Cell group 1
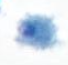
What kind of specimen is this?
Pap test, light microscopy.
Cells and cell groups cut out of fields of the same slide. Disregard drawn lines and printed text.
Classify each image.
The finding here is Trichomonas vaginalis.
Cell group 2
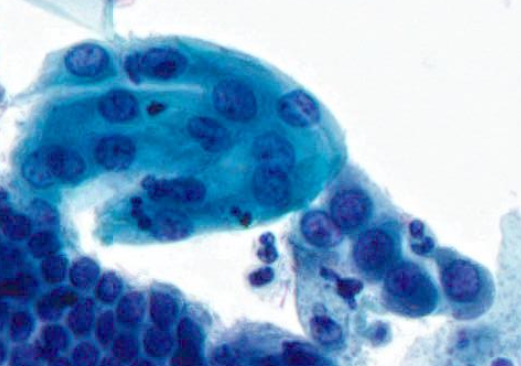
This shows squamous metaplasia.
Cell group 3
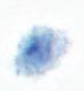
This shows Trichomonas vaginalis.